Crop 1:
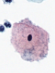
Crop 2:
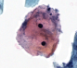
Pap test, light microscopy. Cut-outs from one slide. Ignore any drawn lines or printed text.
Crop 1: superficial squamous cell(s)
Crop 2: superficial squamous cell(s)